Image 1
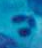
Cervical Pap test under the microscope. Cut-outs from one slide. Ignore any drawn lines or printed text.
{"finding": "neutrophil(s)"}
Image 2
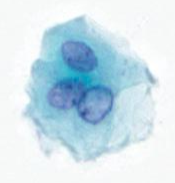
{"finding": "intermediate squamous cell(s)", "category": "normal cellular component"}
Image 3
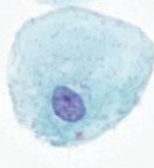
{"finding": "intermediate squamous cell(s)", "category": "normal cellular component"}
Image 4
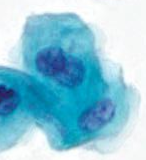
{"finding": "squamous metaplasia", "category": "non-neoplastic finding"}